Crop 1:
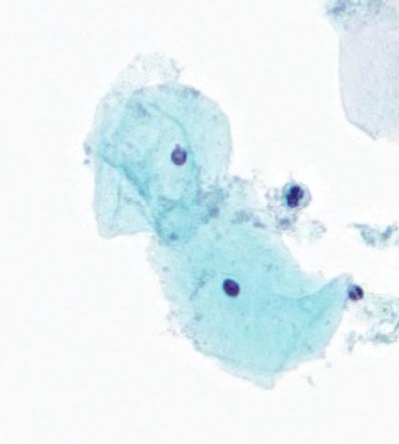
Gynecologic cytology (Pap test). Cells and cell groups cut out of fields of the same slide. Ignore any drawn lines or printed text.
This shows superficial squamous cell(s).
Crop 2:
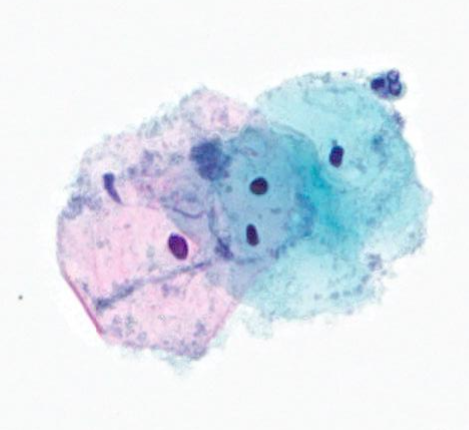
Interpretation: superficial squamous cell(s).
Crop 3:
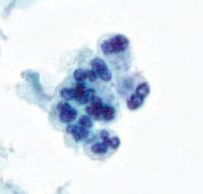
Interpretation: neutrophil(s).
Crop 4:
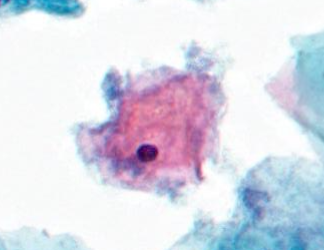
This shows superficial squamous cell(s).
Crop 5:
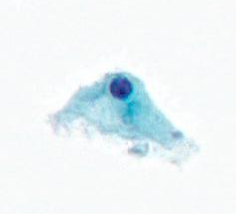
Read as superficial squamous cell(s).
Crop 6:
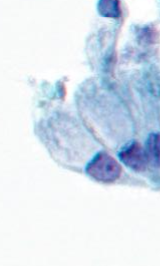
The finding here is endocervical glandular cell(s).
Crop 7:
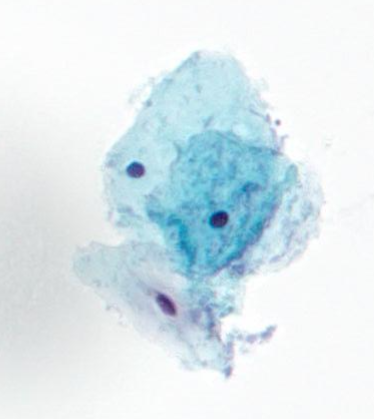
This shows superficial squamous cell(s).
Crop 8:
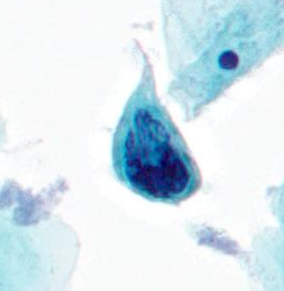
ASC-H.